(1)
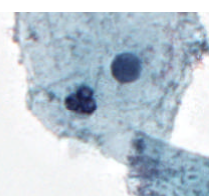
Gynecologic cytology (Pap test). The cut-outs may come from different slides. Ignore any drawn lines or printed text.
Intermediate squamous cell(s).
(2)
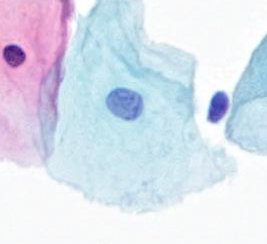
Interpretation: intermediate squamous cell(s).
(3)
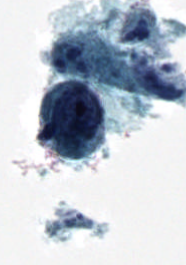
Read as HSIL.
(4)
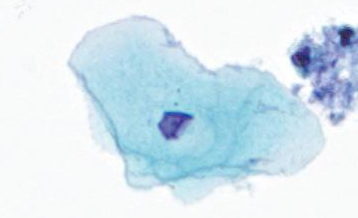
Seen here: intermediate squamous cell(s) (category: normal cellular component).
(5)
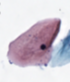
The finding here is superficial squamous cell(s).
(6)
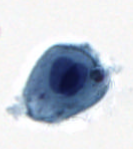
Interpretation: parabasal cell(s).